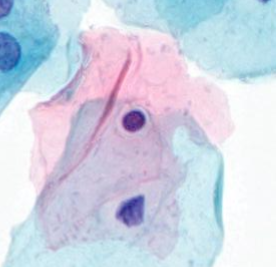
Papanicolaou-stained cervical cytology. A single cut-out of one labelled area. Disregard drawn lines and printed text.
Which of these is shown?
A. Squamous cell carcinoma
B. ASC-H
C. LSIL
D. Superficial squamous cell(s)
D. Superficial squamous cell(s)